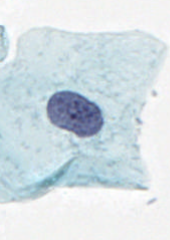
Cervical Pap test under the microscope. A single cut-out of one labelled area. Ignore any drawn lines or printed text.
The finding here is intermediate squamous cell(s).